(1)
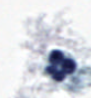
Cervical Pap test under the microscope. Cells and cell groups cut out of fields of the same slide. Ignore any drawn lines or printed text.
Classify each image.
Interpretation: polymorphonuclear neutrophil(s).
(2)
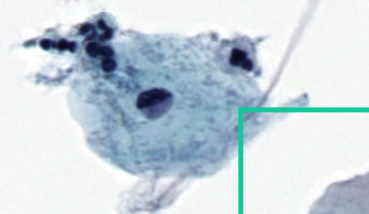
This shows intermediate squamous cell(s).
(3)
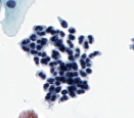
Polymorphonuclear neutrophil(s).
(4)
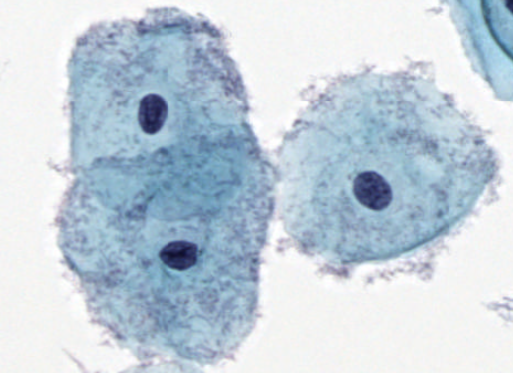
Seen here: Gardnerella vaginalis (shift in flora suggestive of bacterial vaginosis) (category: organism).
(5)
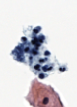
This shows polymorphonuclear neutrophil(s).